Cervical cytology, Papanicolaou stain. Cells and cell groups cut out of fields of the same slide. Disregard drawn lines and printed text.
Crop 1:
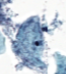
{"finding": "Gardnerella vaginalis", "category": "organism"}
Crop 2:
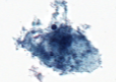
{"finding": "Gardnerella vaginalis", "category": "organism"}